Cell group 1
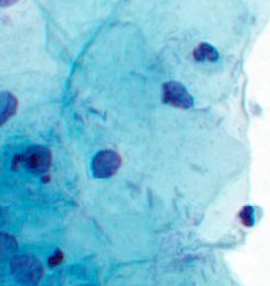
Pap test, light microscopy.
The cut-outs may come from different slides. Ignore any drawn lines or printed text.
{"finding": "intermediate squamous cell(s)", "category": "normal cellular component"}
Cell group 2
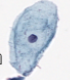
{"finding": "intermediate squamous cell(s)", "category": "normal cellular component"}
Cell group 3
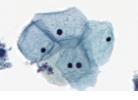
{"finding": "intermediate squamous cell(s)", "category": "normal cellular component"}
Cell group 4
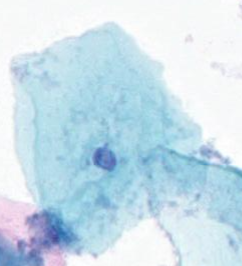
{"finding": "intermediate squamous cell(s)", "category": "normal cellular component"}
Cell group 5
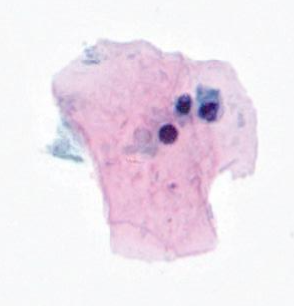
{"finding": "superficial squamous cell(s)", "category": "normal cellular component"}
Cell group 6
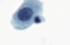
{"finding": "ASC-H", "category": "epithelial cell abnormality, squamous"}
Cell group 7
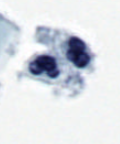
{"finding": "neutrophil(s)"}
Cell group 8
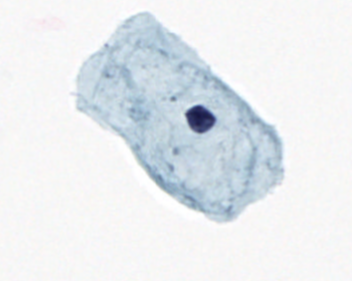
{"finding": "intermediate squamous cell(s)", "category": "normal cellular component"}